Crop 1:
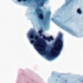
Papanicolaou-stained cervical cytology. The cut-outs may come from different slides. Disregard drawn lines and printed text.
Atypical glandular cells, favor neoplastic (AGC-FN). Category: epithelial cell abnormality, glandular.
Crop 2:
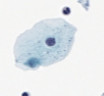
Seen here: intermediate squamous cell(s) (category: normal cellular component).
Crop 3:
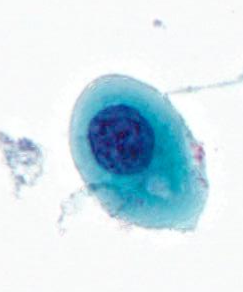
ASC-H.
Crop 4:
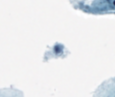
The finding here is Trichomonas vaginalis.